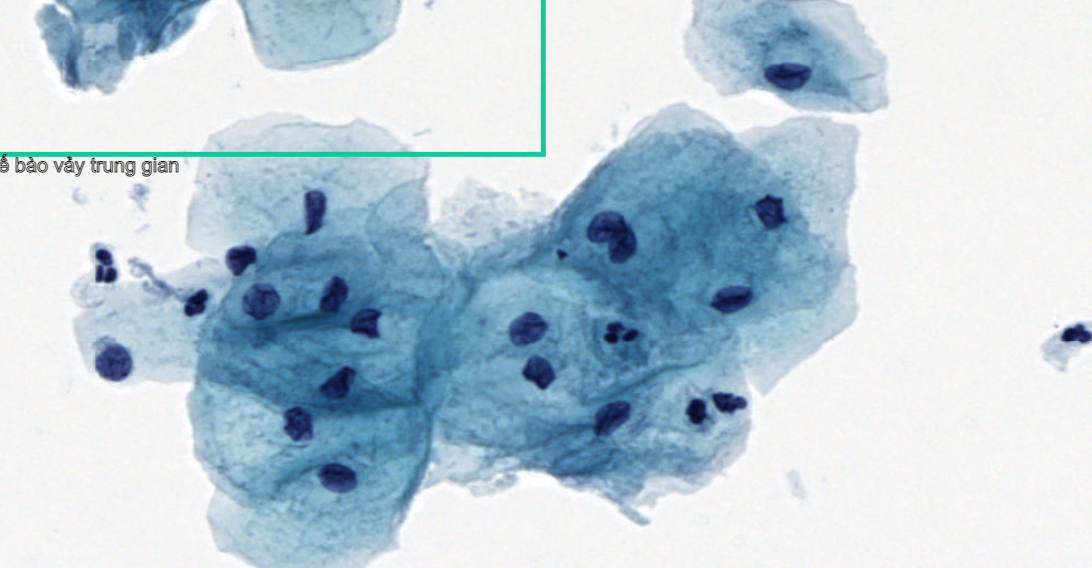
Gynecologic cytology (Pap test).
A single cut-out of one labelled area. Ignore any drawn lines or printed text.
Interpretation: intermediate squamous cell(s).